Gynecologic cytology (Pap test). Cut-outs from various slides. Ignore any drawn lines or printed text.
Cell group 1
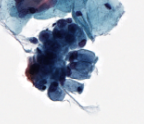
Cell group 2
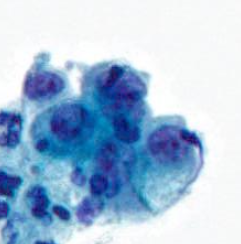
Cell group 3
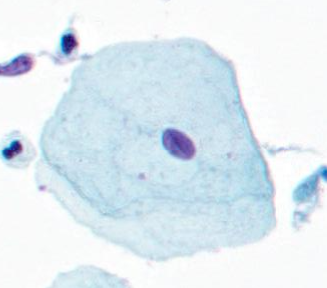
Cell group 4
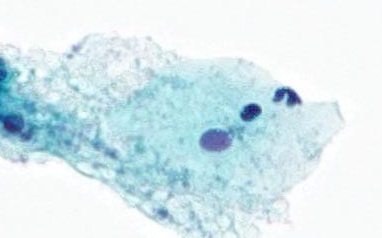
Cell group 1: endocervical glandular cell(s)
Cell group 2: HSV-infected cell(s)
Cell group 3: intermediate squamous cell(s)
Cell group 4: Gardnerella vaginalis